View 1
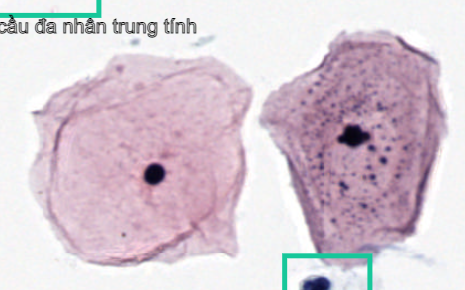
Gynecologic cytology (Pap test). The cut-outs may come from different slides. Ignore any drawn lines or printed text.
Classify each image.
This shows superficial squamous cell(s).
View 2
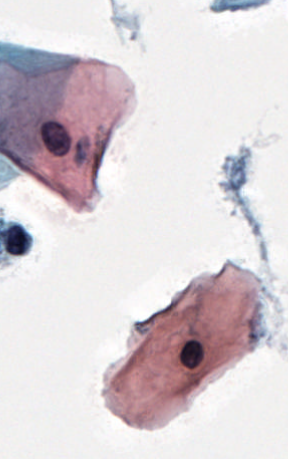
Superficial squamous cell(s). Category: normal cellular component.